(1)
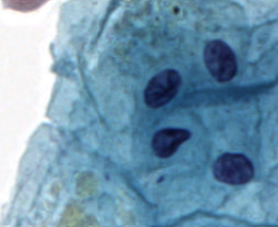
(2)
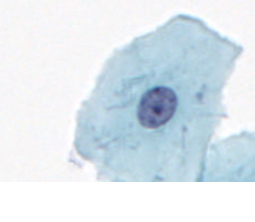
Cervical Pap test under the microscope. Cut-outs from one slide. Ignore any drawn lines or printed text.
Image 1: intermediate squamous cell(s)
Image 2: intermediate squamous cell(s)